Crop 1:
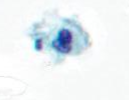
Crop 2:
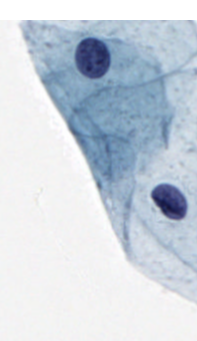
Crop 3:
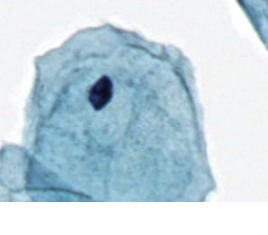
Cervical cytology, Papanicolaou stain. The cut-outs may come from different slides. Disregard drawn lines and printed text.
Crop 1: polymorphonuclear neutrophil(s)
Crop 2: intermediate squamous cell(s)
Crop 3: intermediate squamous cell(s)